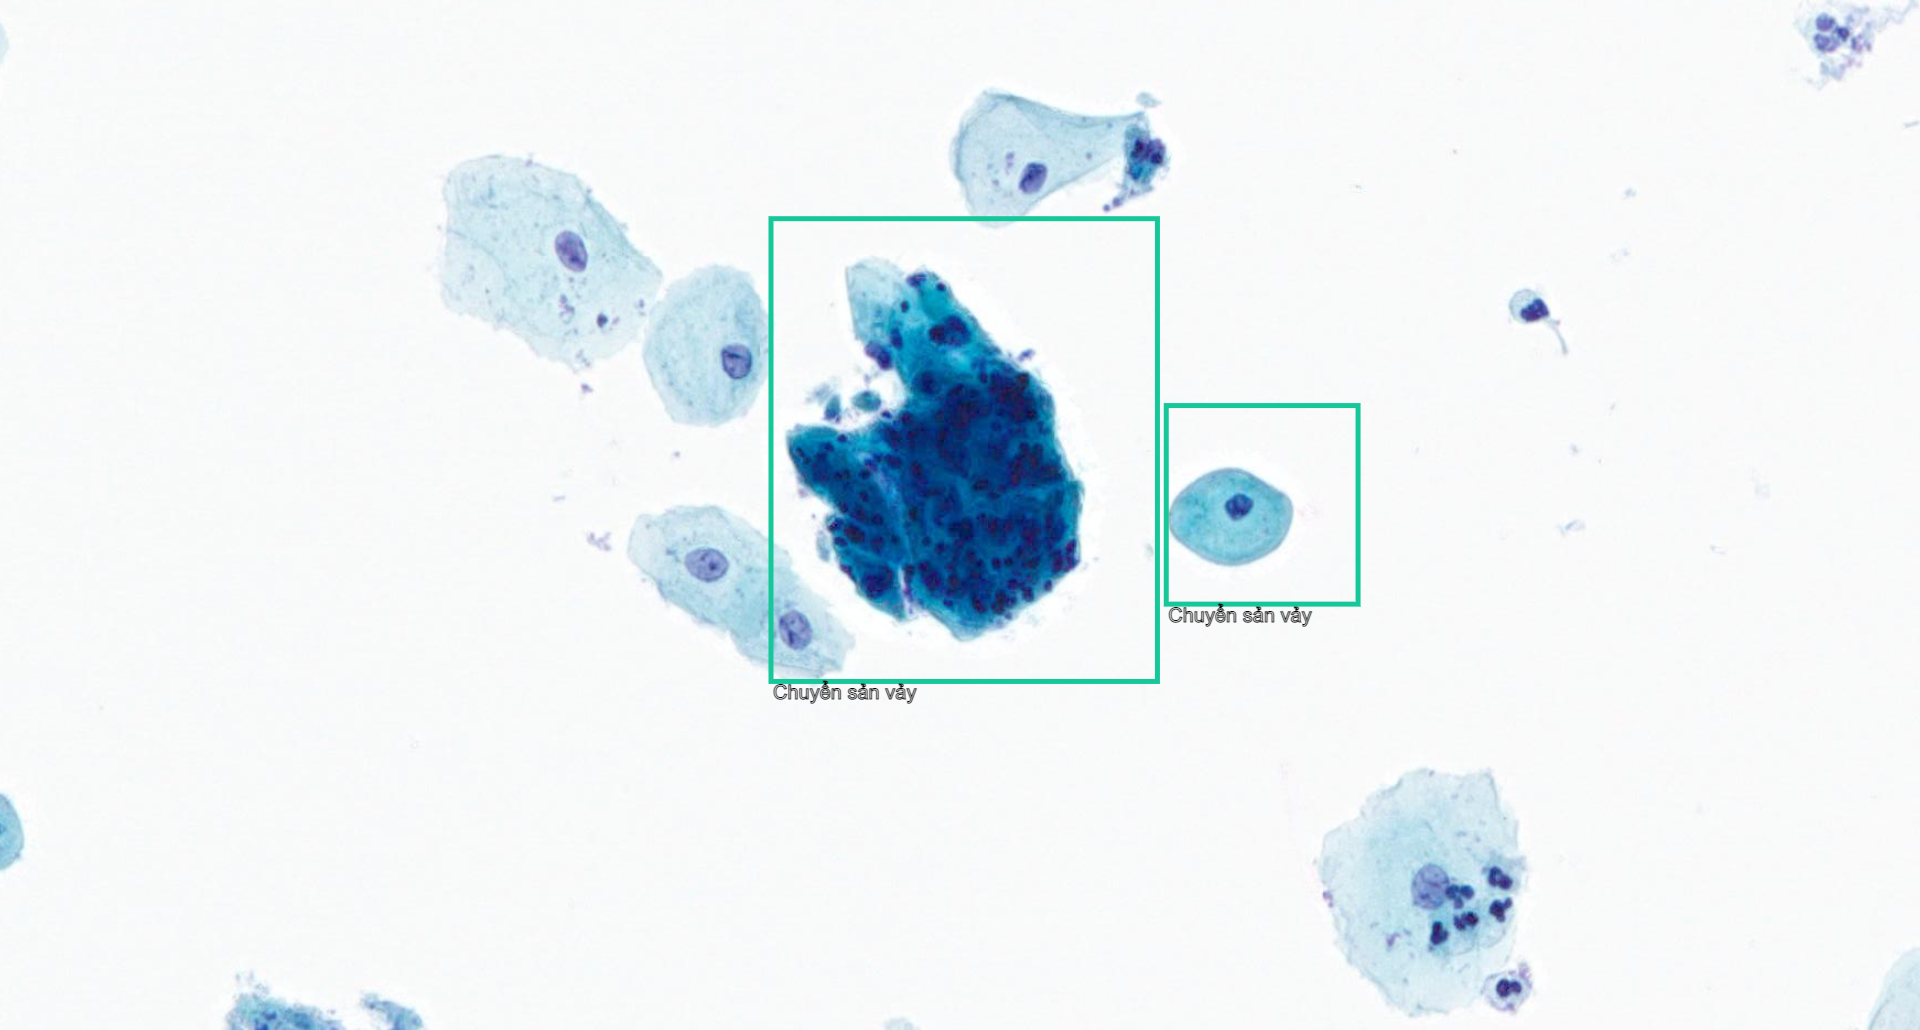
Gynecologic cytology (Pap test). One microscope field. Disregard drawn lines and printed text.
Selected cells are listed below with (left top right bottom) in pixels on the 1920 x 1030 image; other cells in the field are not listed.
1. Squamous cell(s) with repair: (781 234 1112 661)
2. Squamous metaplasia: (1150 453 1358 615)